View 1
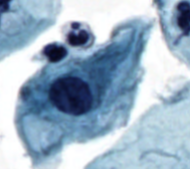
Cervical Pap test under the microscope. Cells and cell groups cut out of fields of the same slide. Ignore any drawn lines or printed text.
This shows ASC-US.
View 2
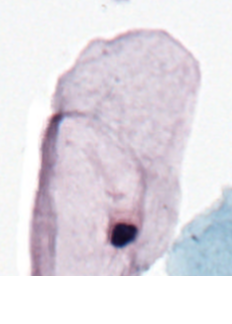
Superficial squamous cell(s). Category: normal cellular component.
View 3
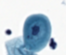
Read as squamous metaplasia.
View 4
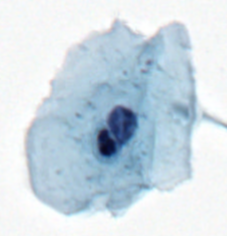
Read as intermediate squamous cell(s).
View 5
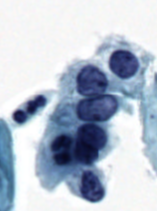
This shows atypical glandular cells, not otherwise specified (AGC-NOS).